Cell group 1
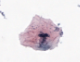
Gynecologic cytology (Pap test).
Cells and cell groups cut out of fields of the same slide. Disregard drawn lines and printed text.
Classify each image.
Read as superficial squamous cell(s).
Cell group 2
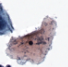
Read as superficial squamous cell(s).
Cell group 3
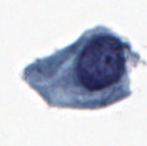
Atypical squamous cells, cannot exclude HSIL (ASC-H). Category: epithelial cell abnormality, squamous.
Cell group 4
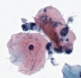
The finding here is superficial squamous cell(s).
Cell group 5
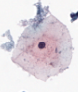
Interpretation: superficial squamous cell(s).
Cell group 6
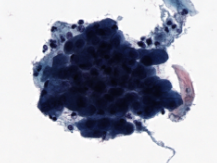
Interpretation: endocervical glandular cell(s).